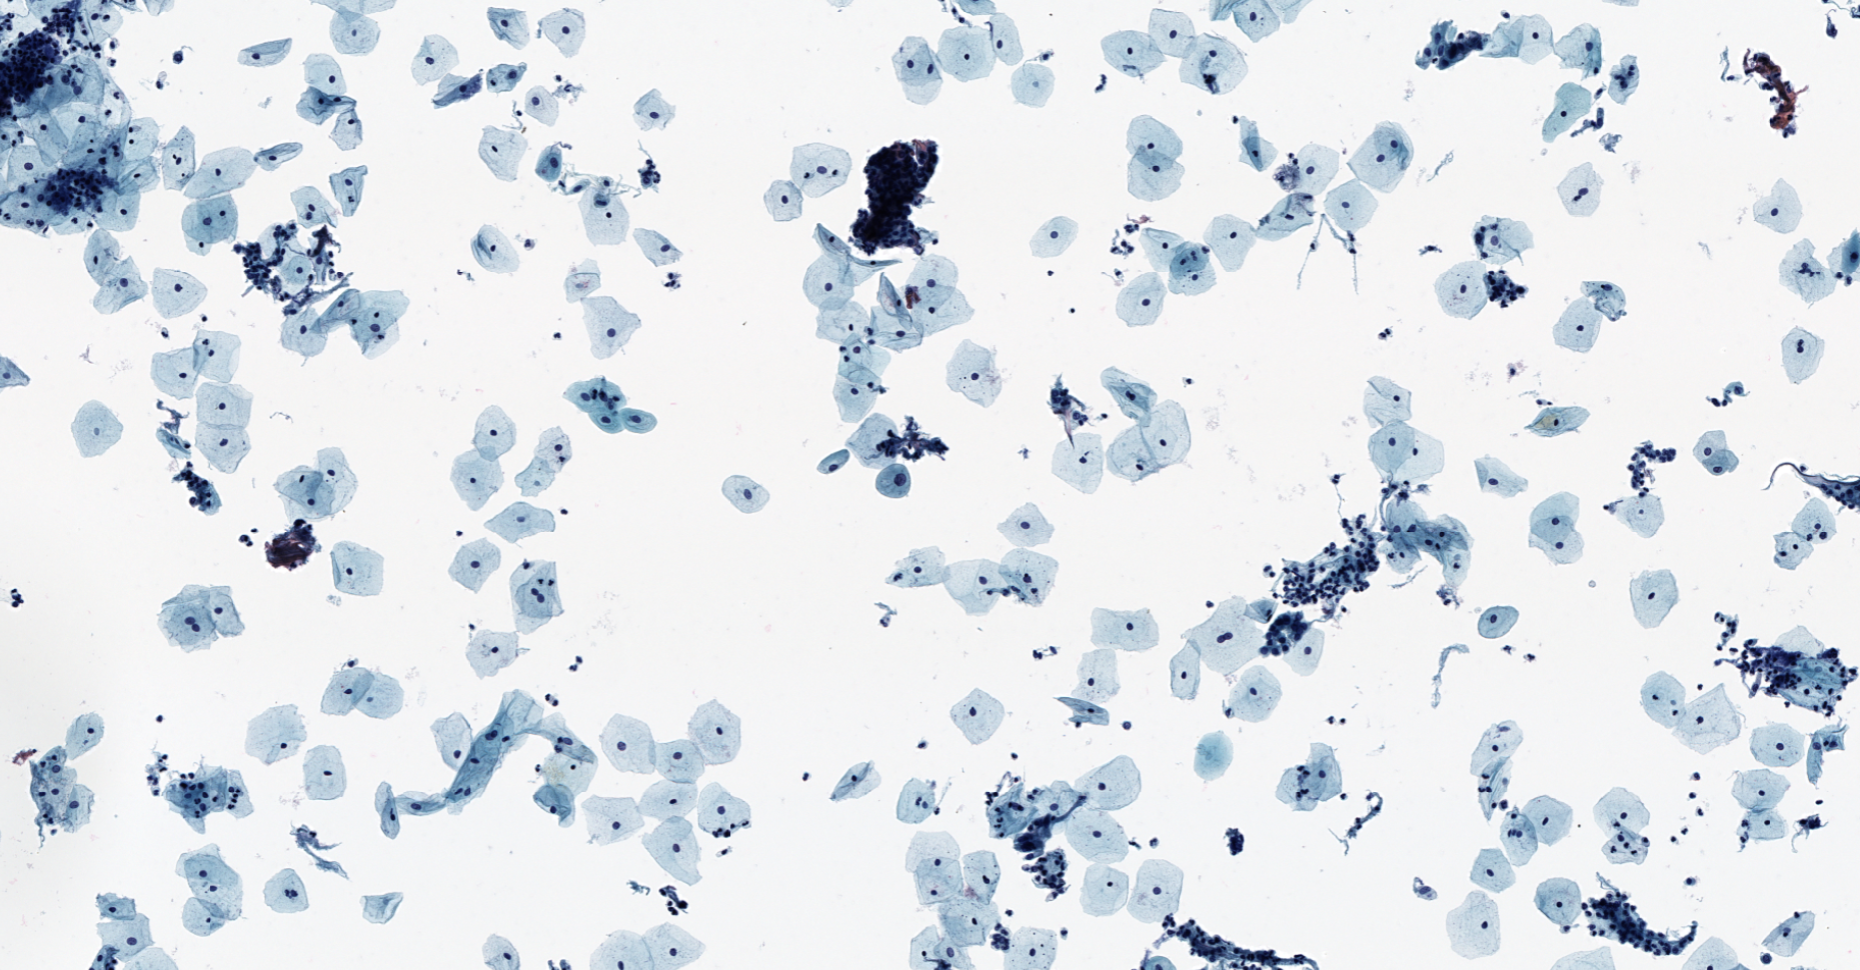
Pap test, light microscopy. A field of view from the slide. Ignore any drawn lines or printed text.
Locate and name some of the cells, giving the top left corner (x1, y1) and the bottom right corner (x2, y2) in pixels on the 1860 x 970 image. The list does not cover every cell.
- x1=167, y1=469, x2=263, y2=575: neutrophil(s)
- x1=632, y1=150, x2=693, y2=202: neutrophil(s)
- x1=1105, y1=212, x2=1150, y2=265: neutrophil(s)
- x1=1607, y1=425, x2=1680, y2=505: neutrophil(s)